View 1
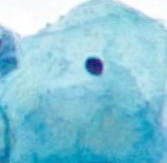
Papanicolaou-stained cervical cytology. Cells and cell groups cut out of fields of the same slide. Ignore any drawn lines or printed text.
Finding: superficial squamous cell(s)
Category: normal cellular component
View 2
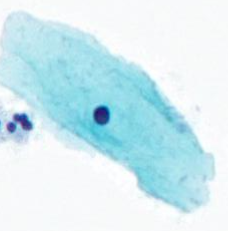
Finding: superficial squamous cell(s)
Category: normal cellular component